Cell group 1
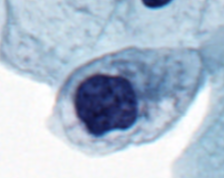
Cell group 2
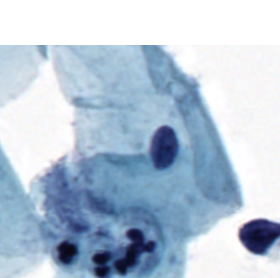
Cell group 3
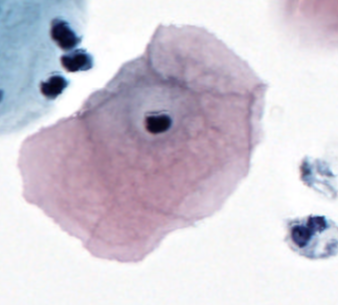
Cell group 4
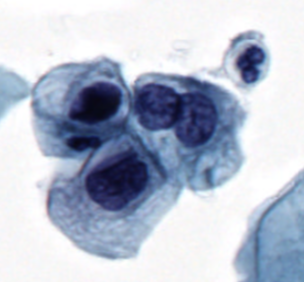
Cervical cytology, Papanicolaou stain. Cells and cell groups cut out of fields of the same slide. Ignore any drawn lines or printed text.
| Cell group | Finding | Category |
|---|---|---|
| 1 | high-grade squamous intraepithelial lesion (HSIL) | epithelial cell abnormality, squamous |
| 2 | intermediate squamous cell(s) | normal cellular component |
| 3 | superficial squamous cell(s) | normal cellular component |
| 4 | ASC-H | epithelial cell abnormality, squamous |